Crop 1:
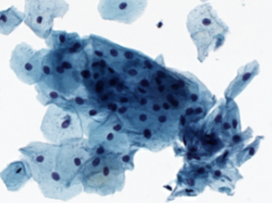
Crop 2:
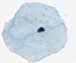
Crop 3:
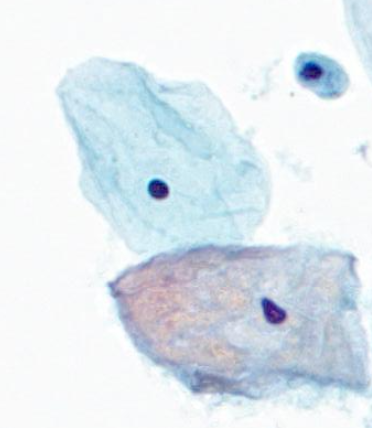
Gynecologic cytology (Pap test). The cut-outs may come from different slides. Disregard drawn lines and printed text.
Crop 1: parabasal cell(s)
Crop 2: superficial squamous cell(s)
Crop 3: superficial squamous cell(s)